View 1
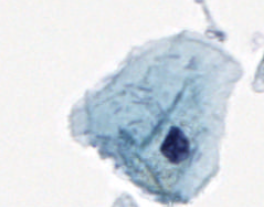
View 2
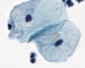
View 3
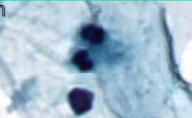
Pap test, light microscopy.
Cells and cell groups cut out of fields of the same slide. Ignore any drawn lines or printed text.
View 1: intermediate squamous cell(s)
View 2: superficial squamous cell(s)
View 3: superficial squamous cell(s)